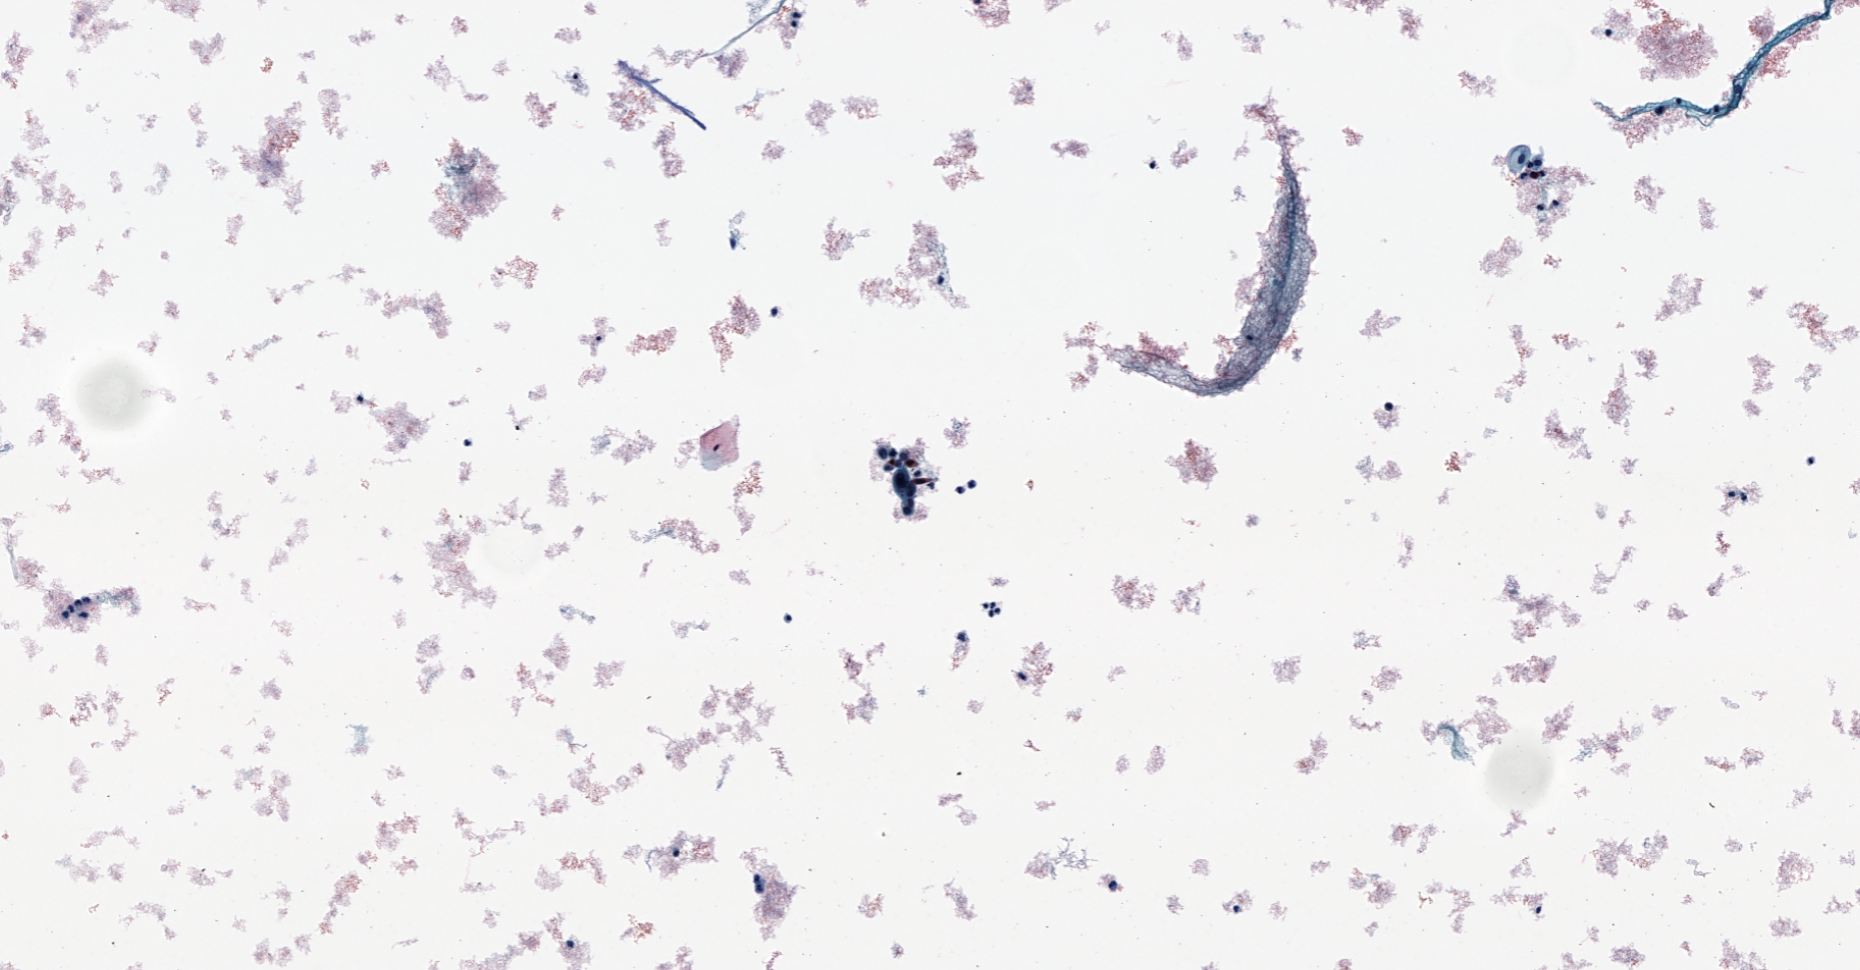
Pap test, light microscopy.
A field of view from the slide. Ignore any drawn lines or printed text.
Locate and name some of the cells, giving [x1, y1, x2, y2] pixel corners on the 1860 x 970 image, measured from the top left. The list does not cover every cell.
Squamous cell carcinoma at [776, 400, 1045, 572]
Lymphocyte(s) at [1346, 382, 1416, 467]